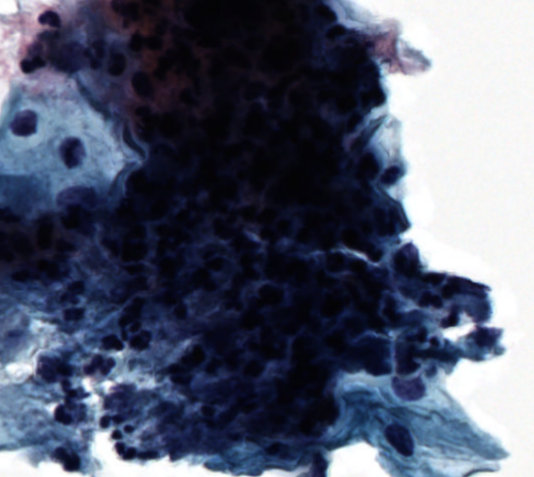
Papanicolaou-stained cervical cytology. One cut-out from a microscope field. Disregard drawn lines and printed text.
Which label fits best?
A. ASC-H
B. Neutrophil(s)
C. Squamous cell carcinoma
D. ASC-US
B. Neutrophil(s)